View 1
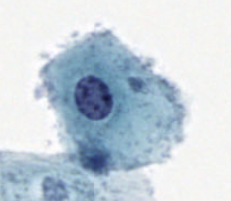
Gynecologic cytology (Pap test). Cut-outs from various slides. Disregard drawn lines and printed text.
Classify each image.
Gardnerella vaginalis. Category: organism.
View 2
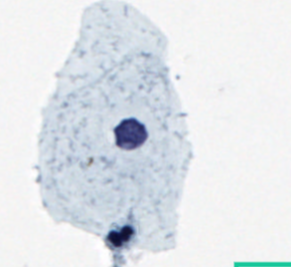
Seen here: superficial squamous cell(s) (category: normal cellular component).
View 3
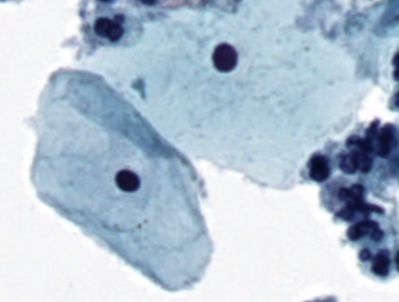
The finding here is superficial squamous cell(s).
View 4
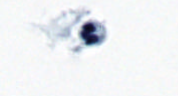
The finding here is polymorphonuclear neutrophil(s).